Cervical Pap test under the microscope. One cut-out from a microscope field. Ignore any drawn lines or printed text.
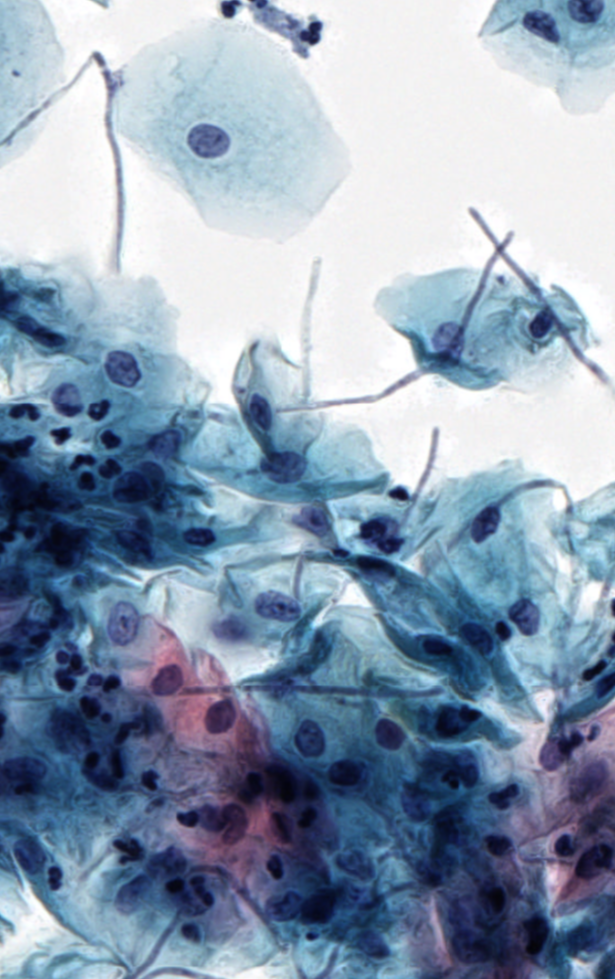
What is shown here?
Interpretation: fungal organisms morphologically consistent with Candida spp.